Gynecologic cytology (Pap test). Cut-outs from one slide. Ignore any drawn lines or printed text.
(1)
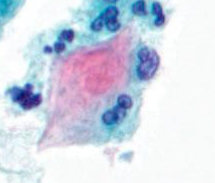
Finding: neutrophil(s)
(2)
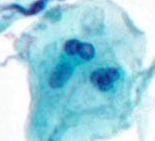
Finding: intermediate squamous cell(s)
Category: normal cellular component
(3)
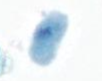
Finding: Trichomonas vaginalis
Category: organism